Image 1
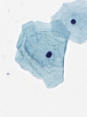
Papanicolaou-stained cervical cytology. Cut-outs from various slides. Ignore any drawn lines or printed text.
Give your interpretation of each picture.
This shows intermediate squamous cell(s).
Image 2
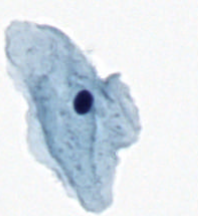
Interpretation: superficial squamous cell(s).
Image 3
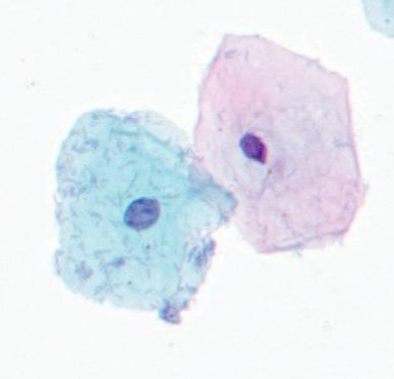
Intermediate squamous cell(s). Category: normal cellular component.
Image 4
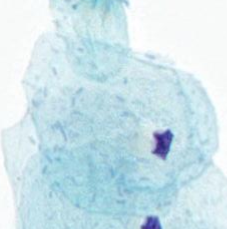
Read as superficial squamous cell(s).
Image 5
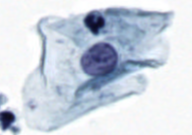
This shows atypical squamous cells of undetermined significance (ASC-US).
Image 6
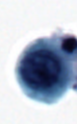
Read as high-grade squamous intraepithelial lesion (HSIL).